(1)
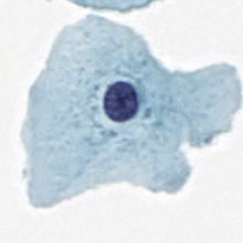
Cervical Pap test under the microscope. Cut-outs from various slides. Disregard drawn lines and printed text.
Finding: intermediate squamous cell(s)
Category: normal cellular component
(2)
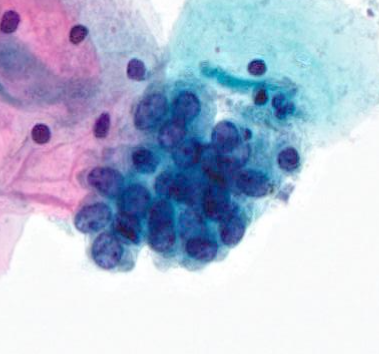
Finding: basal cell(s)
Category: normal cellular component
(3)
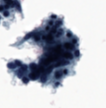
Finding: atypical endometrial cells, NOS
Category: epithelial cell abnormality, glandular
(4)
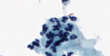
Finding: polymorphonuclear neutrophil(s)
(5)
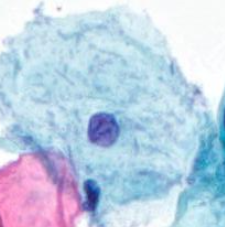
Finding: Gardnerella vaginalis (shift in flora suggestive of bacterial vaginosis)
Category: organism